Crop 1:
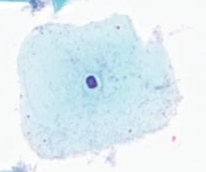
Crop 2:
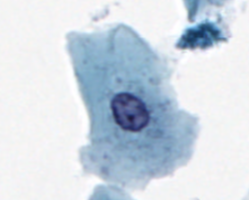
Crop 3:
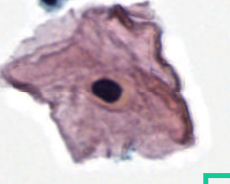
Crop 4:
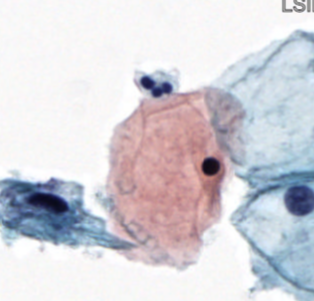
Papanicolaou-stained cervical cytology.
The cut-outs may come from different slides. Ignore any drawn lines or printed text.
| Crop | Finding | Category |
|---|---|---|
| 1 | superficial squamous cell(s) | normal cellular component |
| 2 | intermediate squamous cell(s) | normal cellular component |
| 3 | superficial squamous cell(s) | normal cellular component |
| 4 | superficial squamous cell(s) | normal cellular component |